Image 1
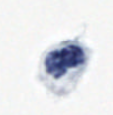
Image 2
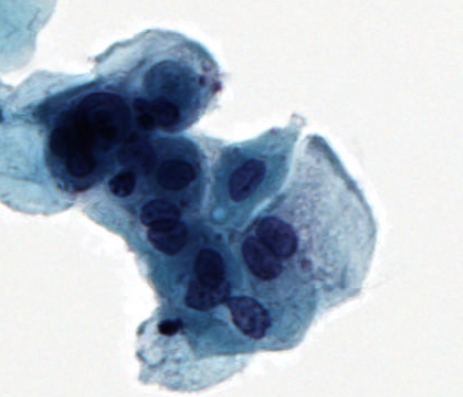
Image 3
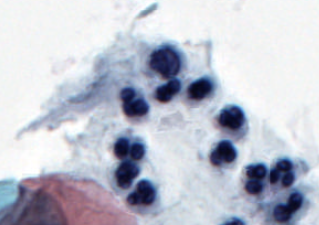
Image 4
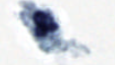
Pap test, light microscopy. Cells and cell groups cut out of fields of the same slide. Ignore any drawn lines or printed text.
Image 1: neutrophil(s)
Image 2: squamous metaplasia
Image 3: neutrophil(s)
Image 4: neutrophil(s)